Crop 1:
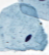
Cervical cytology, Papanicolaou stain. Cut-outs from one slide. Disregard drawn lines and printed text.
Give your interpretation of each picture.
Seen here: superficial squamous cell(s) (category: normal cellular component).
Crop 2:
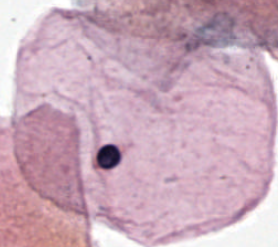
Superficial squamous cell(s).
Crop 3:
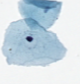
Seen here: superficial squamous cell(s) (category: normal cellular component).
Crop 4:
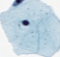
The finding here is superficial squamous cell(s).
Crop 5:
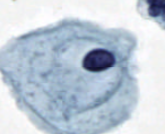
Seen here: intermediate squamous cell(s) (category: normal cellular component).